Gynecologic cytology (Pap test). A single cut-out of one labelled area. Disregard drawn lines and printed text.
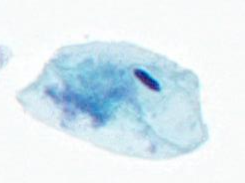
Interpretation: superficial squamous cell(s).